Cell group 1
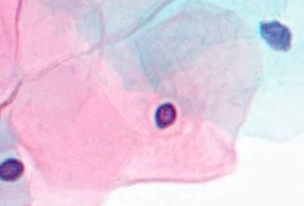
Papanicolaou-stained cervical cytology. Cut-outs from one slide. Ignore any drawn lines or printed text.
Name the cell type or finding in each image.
Seen here: superficial squamous cell(s) (category: normal cellular component).
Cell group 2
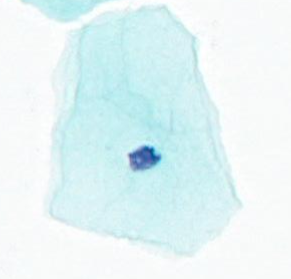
Interpretation: superficial squamous cell(s).
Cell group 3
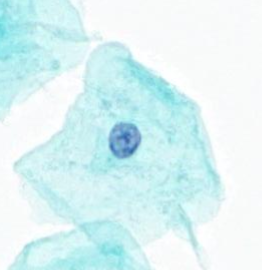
Read as intermediate squamous cell(s).
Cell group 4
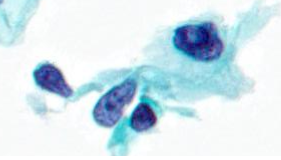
Interpretation: high-grade squamous intraepithelial lesion (HSIL).